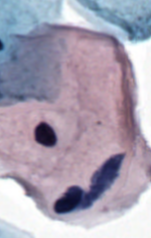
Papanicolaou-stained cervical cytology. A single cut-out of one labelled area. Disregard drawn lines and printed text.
Seen here: superficial squamous cell(s) (category: normal cellular component).